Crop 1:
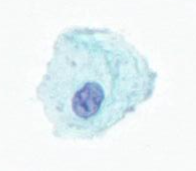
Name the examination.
Cervical Pap test under the microscope.
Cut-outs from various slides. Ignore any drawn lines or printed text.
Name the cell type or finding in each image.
Seen here: intermediate squamous cell(s) (category: normal cellular component).
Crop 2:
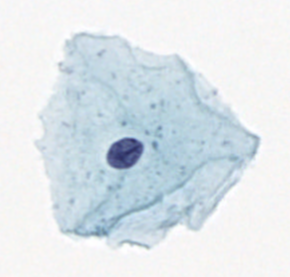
The finding here is intermediate squamous cell(s).
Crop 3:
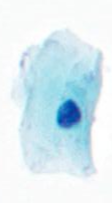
Seen here: intermediate squamous cell(s) (category: normal cellular component).
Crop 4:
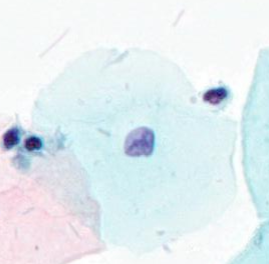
The finding here is intermediate squamous cell(s).
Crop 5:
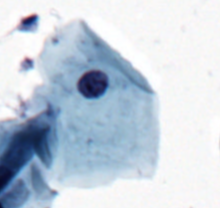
The finding here is superficial squamous cell(s).